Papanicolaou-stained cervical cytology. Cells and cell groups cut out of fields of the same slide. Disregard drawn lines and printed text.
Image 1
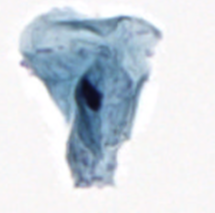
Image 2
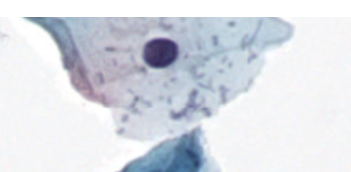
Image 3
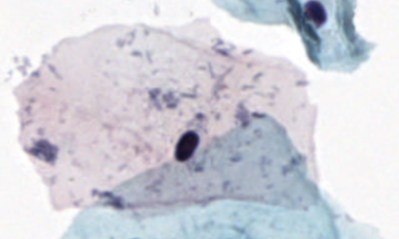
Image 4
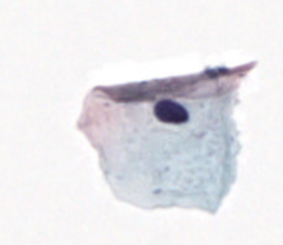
Image 1: superficial squamous cell(s)
Image 2: intermediate squamous cell(s)
Image 3: superficial squamous cell(s)
Image 4: superficial squamous cell(s)